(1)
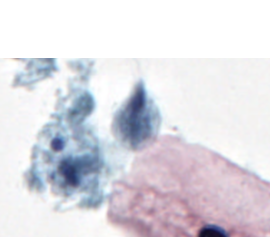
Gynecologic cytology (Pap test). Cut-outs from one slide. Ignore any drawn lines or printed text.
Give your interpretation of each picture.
Read as Trichomonas vaginalis.
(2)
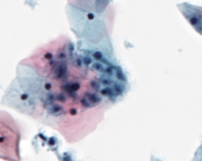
Seen here: Trichomonas vaginalis (category: organism).
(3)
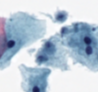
Read as Trichomonas vaginalis.
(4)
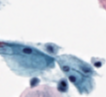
This shows Trichomonas vaginalis.
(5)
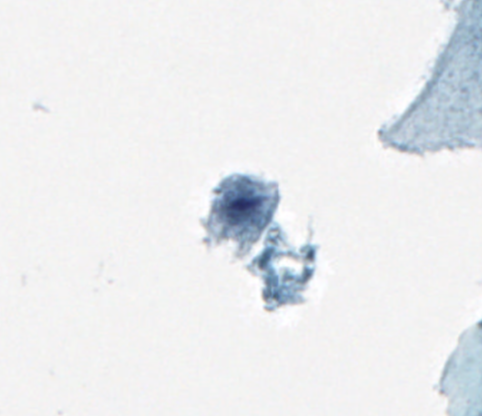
Trichomonas vaginalis.
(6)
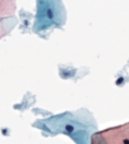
This shows Trichomonas vaginalis.
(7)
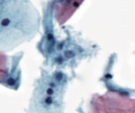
Interpretation: Trichomonas vaginalis.
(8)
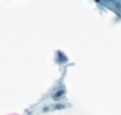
Trichomonas vaginalis.